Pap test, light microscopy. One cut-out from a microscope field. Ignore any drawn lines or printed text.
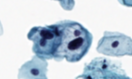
Seen here: LSIL (category: epithelial cell abnormality, squamous).